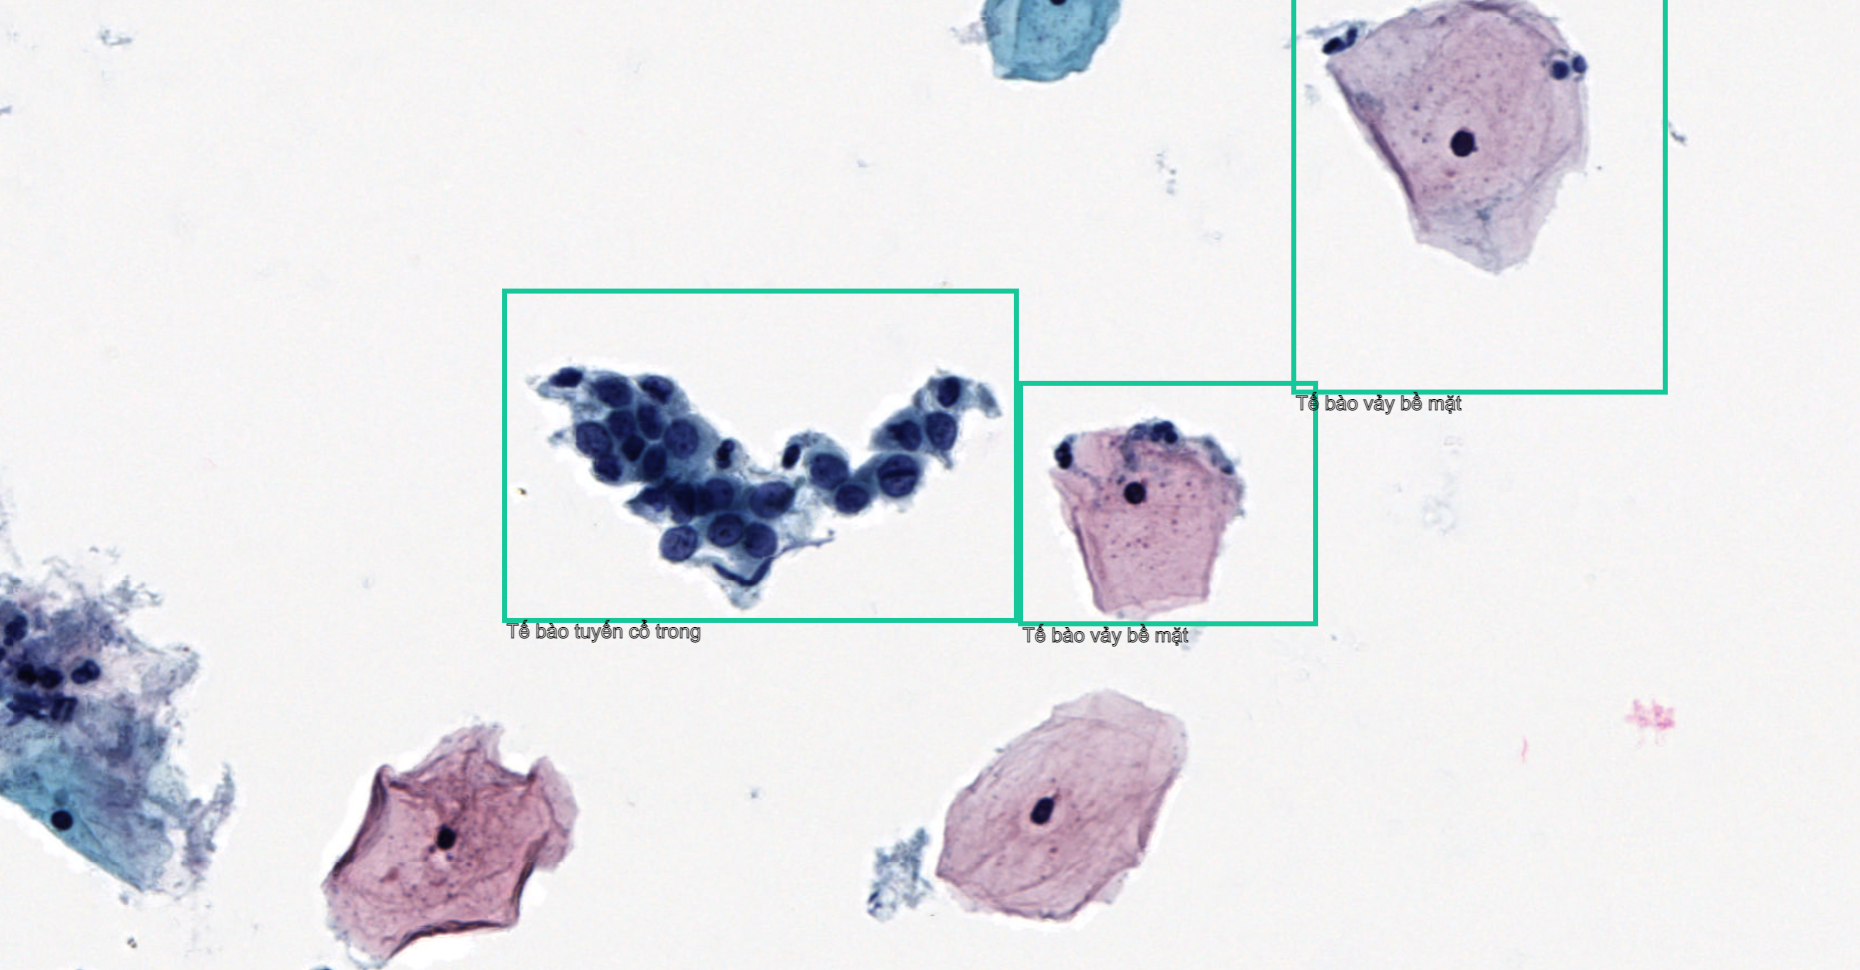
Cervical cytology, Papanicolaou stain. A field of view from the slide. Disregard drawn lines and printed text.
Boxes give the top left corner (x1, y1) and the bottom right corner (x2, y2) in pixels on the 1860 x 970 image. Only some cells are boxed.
1. Superficial squamous cell(s): x1=0, y1=685, x2=207, y2=888
2. Superficial squamous cell(s): x1=277, y1=676, x2=614, y2=949
3. Endocervical glandular cell(s): x1=505, y1=291, x2=1016, y2=620
4. Superficial squamous cell(s): x1=859, y1=665, x2=1233, y2=970
5. Superficial squamous cell(s): x1=1021, y1=383, x2=1316, y2=624
6. Neutrophil(s): x1=1043, y1=395, x2=1190, y2=477
7. Superficial squamous cell(s): x1=1294, y1=0, x2=1665, y2=392